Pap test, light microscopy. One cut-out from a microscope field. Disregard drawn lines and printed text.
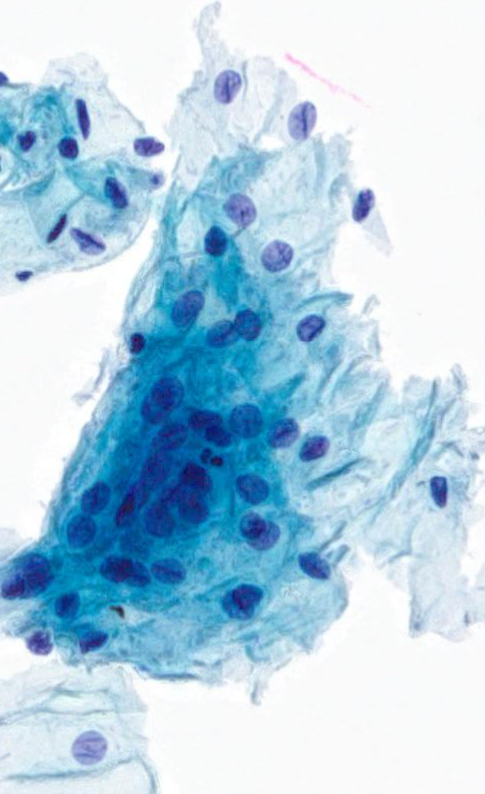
The finding here is intermediate squamous cell(s).